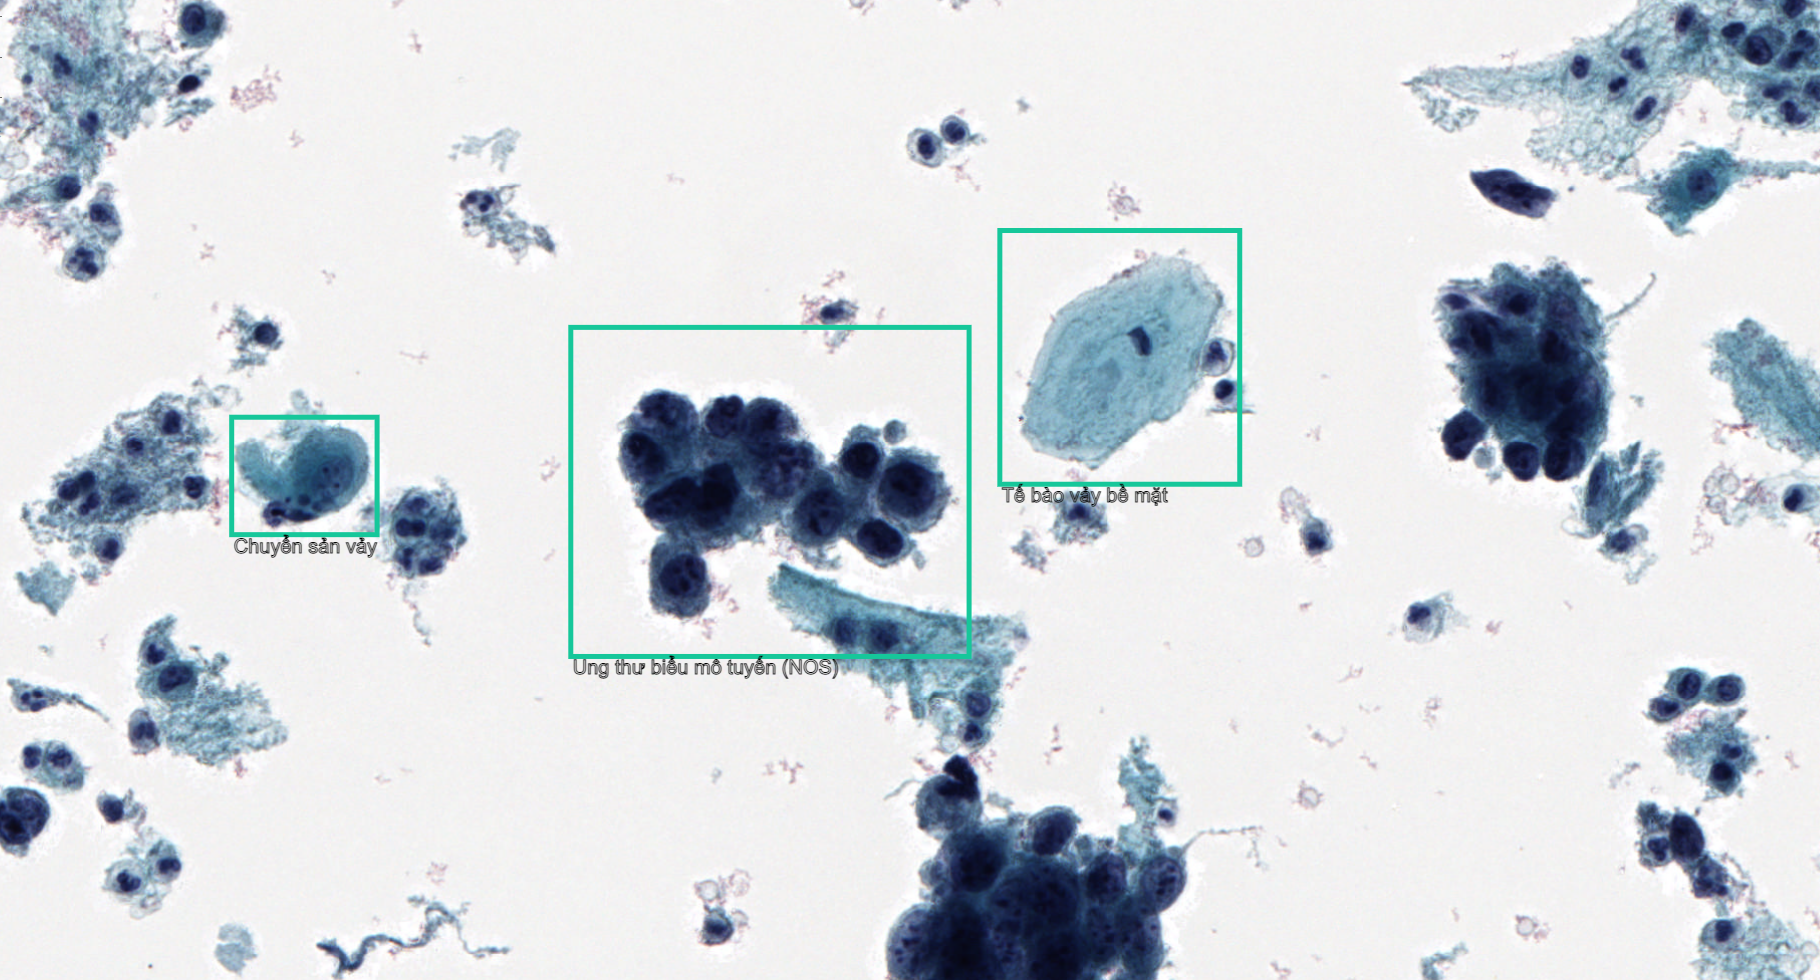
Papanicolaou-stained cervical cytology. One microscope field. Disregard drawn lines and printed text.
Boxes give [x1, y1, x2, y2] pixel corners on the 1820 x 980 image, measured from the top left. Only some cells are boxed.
- [232, 417, 377, 535]: squamous cell(s) with repair
- [571, 327, 969, 656]: high-grade squamous intraepithelial lesion (HSIL)
- [874, 733, 1201, 973]: high-grade squamous intraepithelial lesion (HSIL)
- [1000, 230, 1240, 484]: superficial squamous cell(s)
- [1357, 214, 1664, 507]: high-grade squamous intraepithelial lesion (HSIL)
- [1541, 766, 1795, 943]: high-grade squamous intraepithelial lesion (HSIL)